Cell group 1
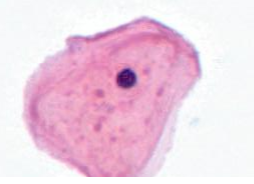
Cervical Pap test under the microscope.
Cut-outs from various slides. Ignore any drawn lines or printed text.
Superficial squamous cell(s). Category: normal cellular component.
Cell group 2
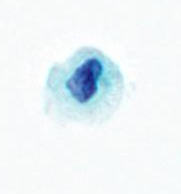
This shows ASC-H.
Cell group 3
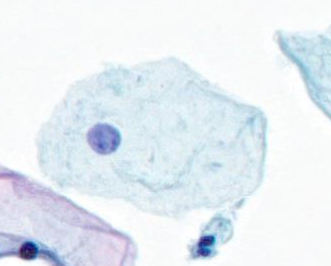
Interpretation: intermediate squamous cell(s).
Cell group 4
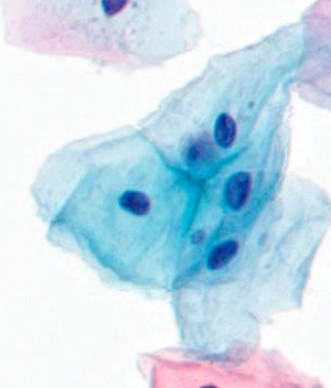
Intermediate squamous cell(s).
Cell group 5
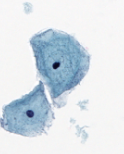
Intermediate squamous cell(s). Category: normal cellular component.